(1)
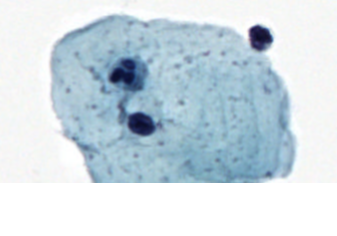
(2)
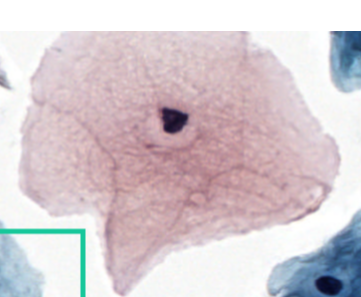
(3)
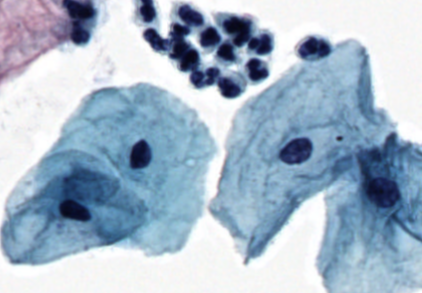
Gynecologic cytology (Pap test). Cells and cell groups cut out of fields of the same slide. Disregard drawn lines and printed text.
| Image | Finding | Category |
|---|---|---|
| 1 | intermediate squamous cell(s) | normal cellular component |
| 2 | superficial squamous cell(s) | normal cellular component |
| 3 | intermediate squamous cell(s) | normal cellular component |